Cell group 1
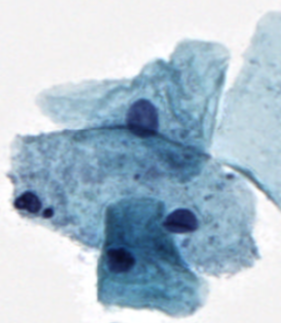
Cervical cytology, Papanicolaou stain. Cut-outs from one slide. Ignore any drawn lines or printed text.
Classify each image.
This shows intermediate squamous cell(s).
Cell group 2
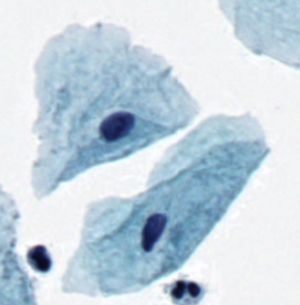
Interpretation: intermediate squamous cell(s).
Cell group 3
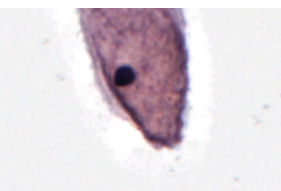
Superficial squamous cell(s). Category: normal cellular component.
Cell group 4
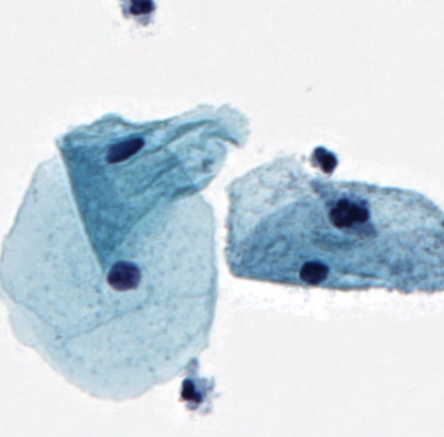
This shows intermediate squamous cell(s).